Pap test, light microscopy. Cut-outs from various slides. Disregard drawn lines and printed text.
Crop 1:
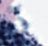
Interpretation: Trichomonas vaginalis.
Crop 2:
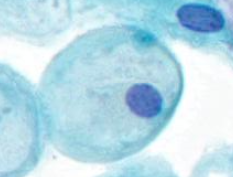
Seen here: intermediate squamous cell(s) (category: normal cellular component).
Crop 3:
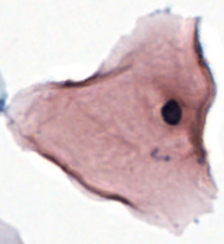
Read as superficial squamous cell(s).
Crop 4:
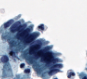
Read as endocervical cell(s).
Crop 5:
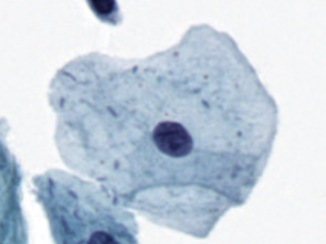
Seen here: intermediate squamous cell(s) (category: normal cellular component).